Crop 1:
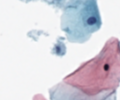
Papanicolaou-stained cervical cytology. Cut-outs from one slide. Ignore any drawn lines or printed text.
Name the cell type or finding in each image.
Read as Trichomonas vaginalis.
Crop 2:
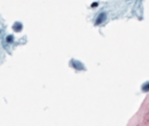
The finding here is Trichomonas vaginalis.
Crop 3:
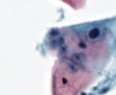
Trichomonas vaginalis. Category: organism.